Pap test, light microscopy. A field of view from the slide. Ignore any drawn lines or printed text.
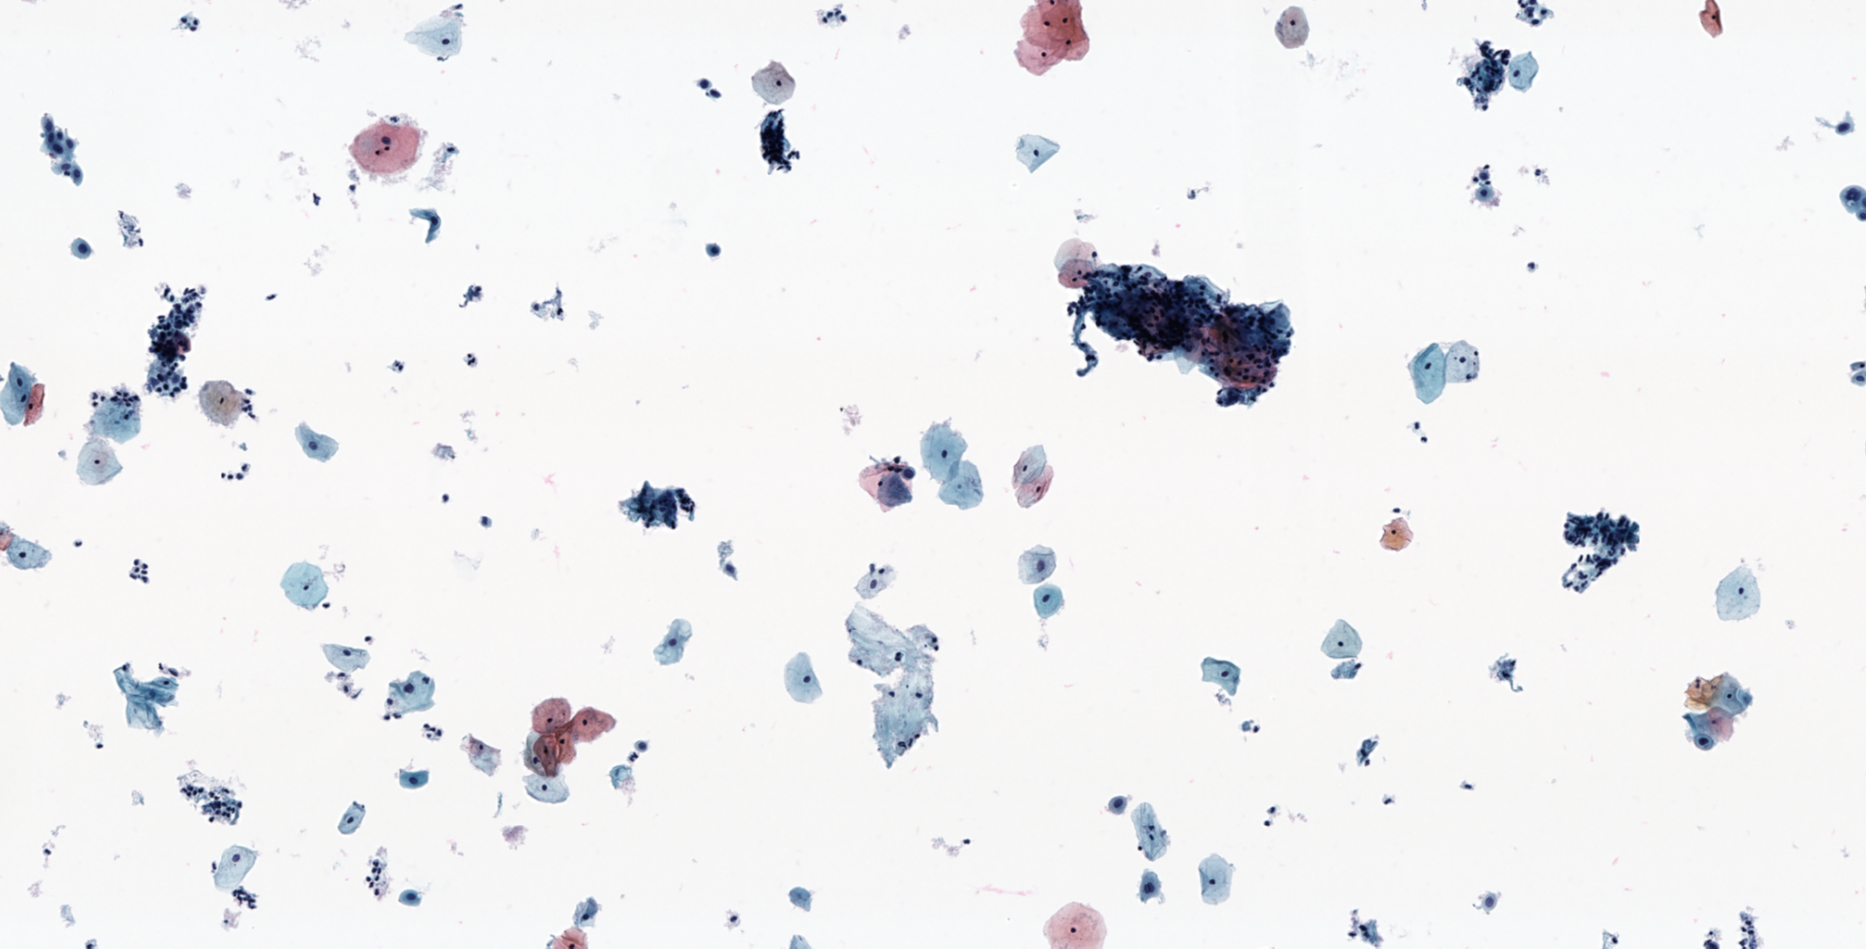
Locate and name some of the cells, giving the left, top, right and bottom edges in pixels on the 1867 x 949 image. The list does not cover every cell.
Parabasal cell(s) at left=27, top=206, right=149, bottom=289
Parabasal cell(s) at left=372, top=874, right=454, bottom=924
Superficial squamous cell(s) at left=504, top=687, right=631, bottom=779
ASC-H at left=629, top=40, right=791, bottom=145
ASC-H at left=850, top=438, right=964, bottom=517
Low-grade squamous intraepithelial lesion (LSIL) at left=1111, top=865, right=1191, bottom=905